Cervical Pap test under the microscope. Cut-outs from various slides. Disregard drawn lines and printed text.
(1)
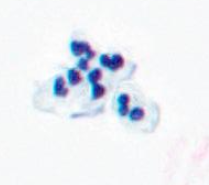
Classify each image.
Neutrophil(s).
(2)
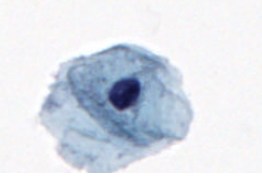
Interpretation: intermediate squamous cell(s).
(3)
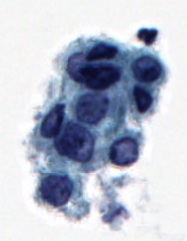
Atypical squamous cells, cannot exclude HSIL (ASC-H).
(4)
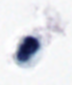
Read as neutrophil(s).
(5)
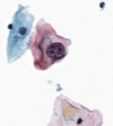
The finding here is low-grade squamous intraepithelial lesion (LSIL).